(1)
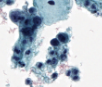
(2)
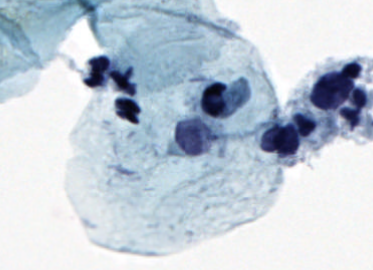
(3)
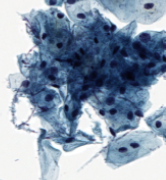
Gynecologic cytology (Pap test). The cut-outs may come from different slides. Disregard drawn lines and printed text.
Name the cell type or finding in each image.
Image 1: HSIL
Image 2: intermediate squamous cell(s)
Image 3: fungal organisms morphologically consistent with Candida spp.